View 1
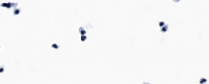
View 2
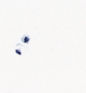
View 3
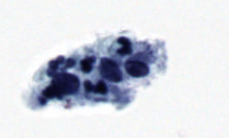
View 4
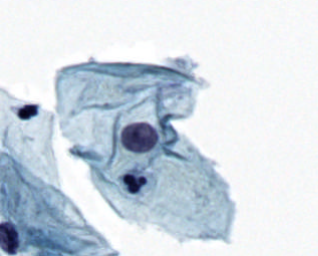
Papanicolaou-stained cervical cytology.
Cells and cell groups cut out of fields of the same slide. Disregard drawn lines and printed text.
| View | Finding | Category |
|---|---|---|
| 1 | neutrophil(s) | - |
| 2 | neutrophil(s) | - |
| 3 | neutrophil(s) | - |
| 4 | intermediate squamous cell(s) | normal cellular component |